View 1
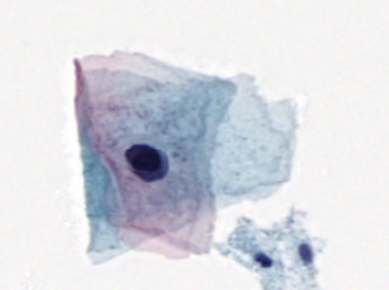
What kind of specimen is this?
Papanicolaou-stained cervical cytology.
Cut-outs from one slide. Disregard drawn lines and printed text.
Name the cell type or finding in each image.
Read as intermediate squamous cell(s).
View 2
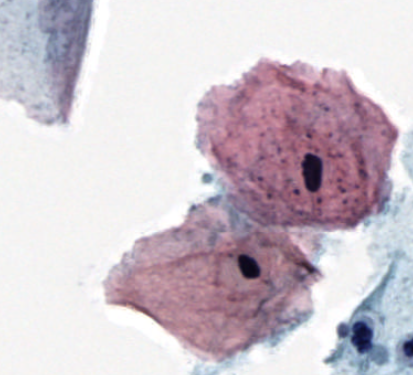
The finding here is Gardnerella vaginalis.
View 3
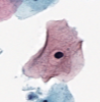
Superficial squamous cell(s). Category: normal cellular component.
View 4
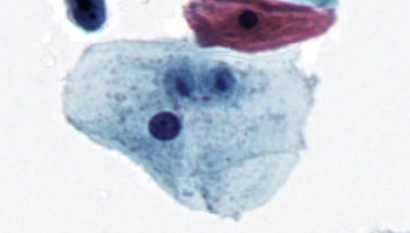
Gardnerella vaginalis.
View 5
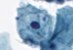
Gardnerella vaginalis. Category: organism.
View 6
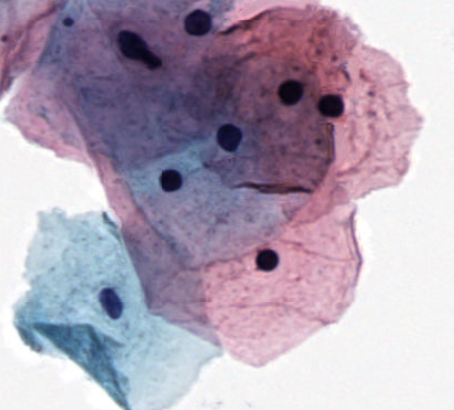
Seen here: Gardnerella vaginalis (category: organism).
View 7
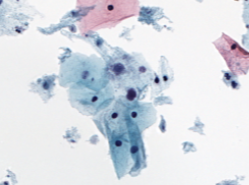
Read as Gardnerella vaginalis.
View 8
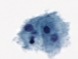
Seen here: Gardnerella vaginalis (category: organism).